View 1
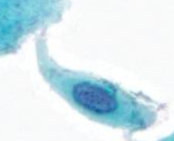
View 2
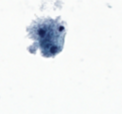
Papanicolaou-stained cervical cytology.
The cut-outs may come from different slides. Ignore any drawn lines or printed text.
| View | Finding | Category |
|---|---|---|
| 1 | squamous metaplasia | non-neoplastic finding |
| 2 | Gardnerella vaginalis (shift in flora suggestive of bacterial vaginosis) | organism |